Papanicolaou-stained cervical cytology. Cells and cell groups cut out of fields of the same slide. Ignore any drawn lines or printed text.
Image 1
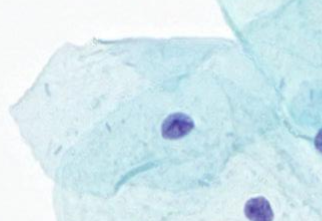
This shows intermediate squamous cell(s).
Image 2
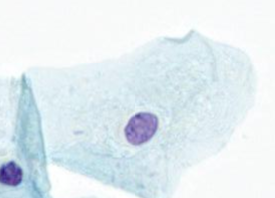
Intermediate squamous cell(s).
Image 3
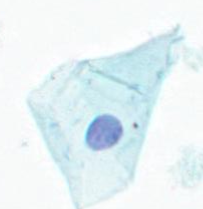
Intermediate squamous cell(s).
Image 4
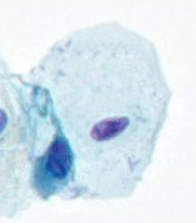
Read as intermediate squamous cell(s).
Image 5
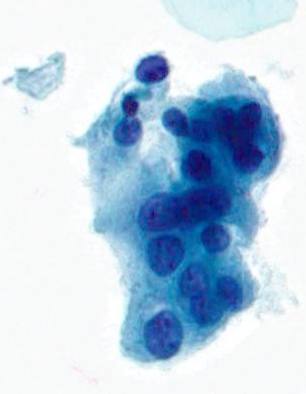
Atypical glandular cells, favor neoplastic (AGC-FN).
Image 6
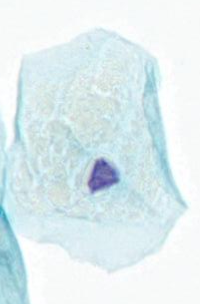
Read as intermediate squamous cell(s).
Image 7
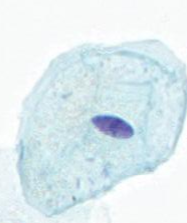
Read as intermediate squamous cell(s).
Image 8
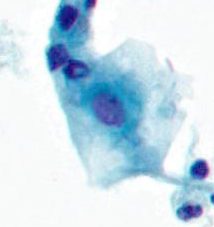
Intermediate squamous cell(s).